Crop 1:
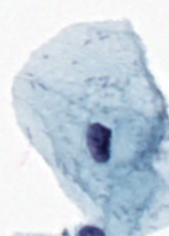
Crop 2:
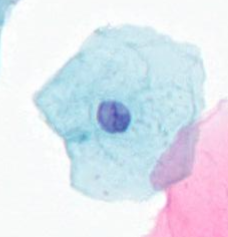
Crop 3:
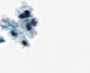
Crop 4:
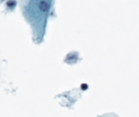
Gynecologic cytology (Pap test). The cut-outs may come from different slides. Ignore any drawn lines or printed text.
Crop 1: intermediate squamous cell(s)
Crop 2: intermediate squamous cell(s)
Crop 3: polymorphonuclear neutrophil(s)
Crop 4: Trichomonas vaginalis